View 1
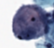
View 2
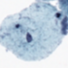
Pap test, light microscopy.
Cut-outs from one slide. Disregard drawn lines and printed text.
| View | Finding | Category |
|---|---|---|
| 1 | shift in flora suggestive of bacterial vaginosis | organism |
| 2 | intermediate squamous cell(s) | normal cellular component |